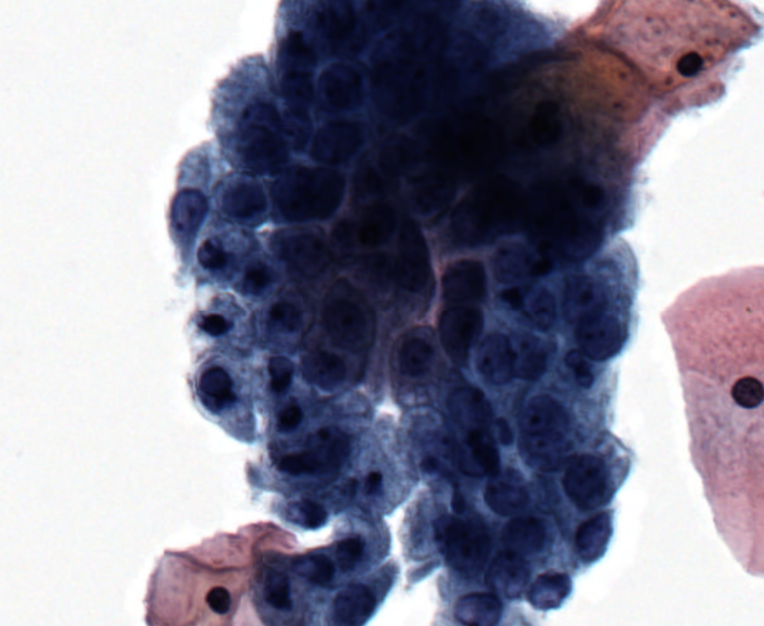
Cervical Pap test under the microscope.
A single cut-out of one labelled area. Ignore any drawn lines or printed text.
The finding here is endocervical glandular cell(s).